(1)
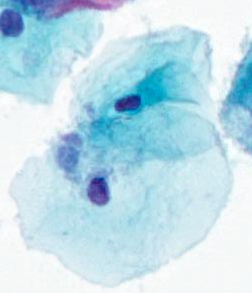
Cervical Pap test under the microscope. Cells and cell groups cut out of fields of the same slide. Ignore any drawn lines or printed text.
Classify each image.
This shows superficial squamous cell(s).
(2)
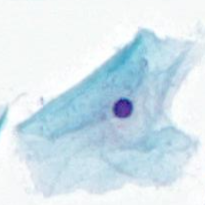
Read as superficial squamous cell(s).
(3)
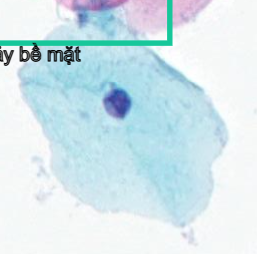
Intermediate squamous cell(s). Category: normal cellular component.
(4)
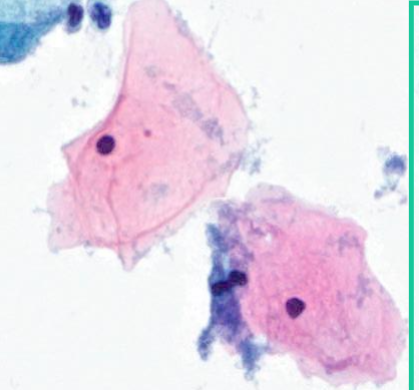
Superficial squamous cell(s).
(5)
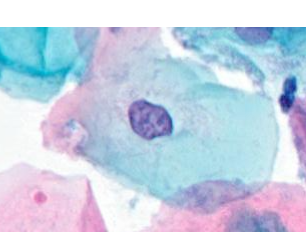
Read as intermediate squamous cell(s).
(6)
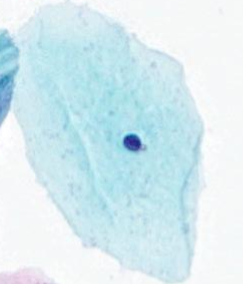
Read as superficial squamous cell(s).
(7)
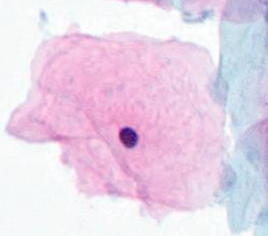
Interpretation: superficial squamous cell(s).
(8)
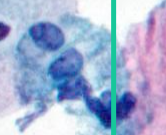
Seen here: endocervical glandular cell(s) (category: normal cellular component).